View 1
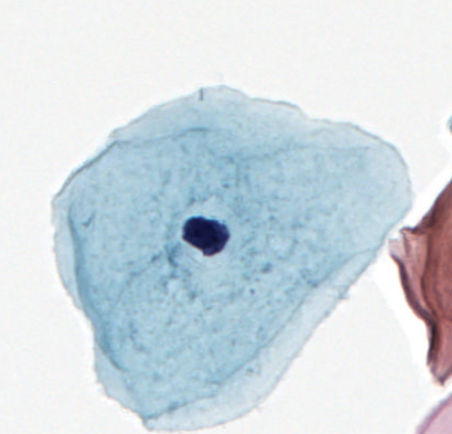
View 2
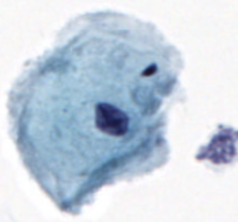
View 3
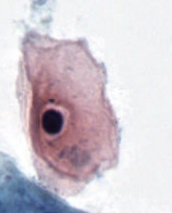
Pap test, light microscopy.
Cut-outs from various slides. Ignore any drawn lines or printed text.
View 1: superficial squamous cell(s)
View 2: intermediate squamous cell(s)
View 3: squamous cell(s) with a perinuclear halo